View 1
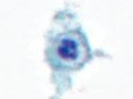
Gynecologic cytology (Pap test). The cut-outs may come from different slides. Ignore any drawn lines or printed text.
Read as polymorphonuclear neutrophil(s).
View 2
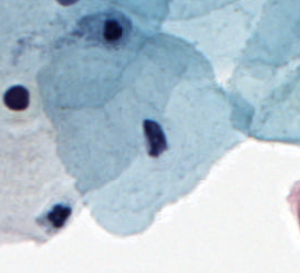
Interpretation: superficial squamous cell(s).
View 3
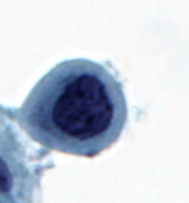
Seen here: high-grade squamous intraepithelial lesion (HSIL) (category: epithelial cell abnormality, squamous).
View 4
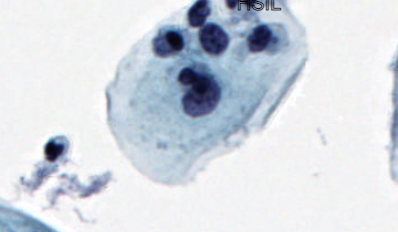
Seen here: intermediate squamous cell(s) (category: normal cellular component).
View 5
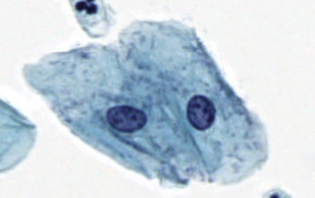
Seen here: intermediate squamous cell(s) (category: normal cellular component).
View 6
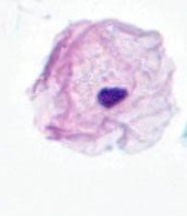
Superficial squamous cell(s). Category: normal cellular component.